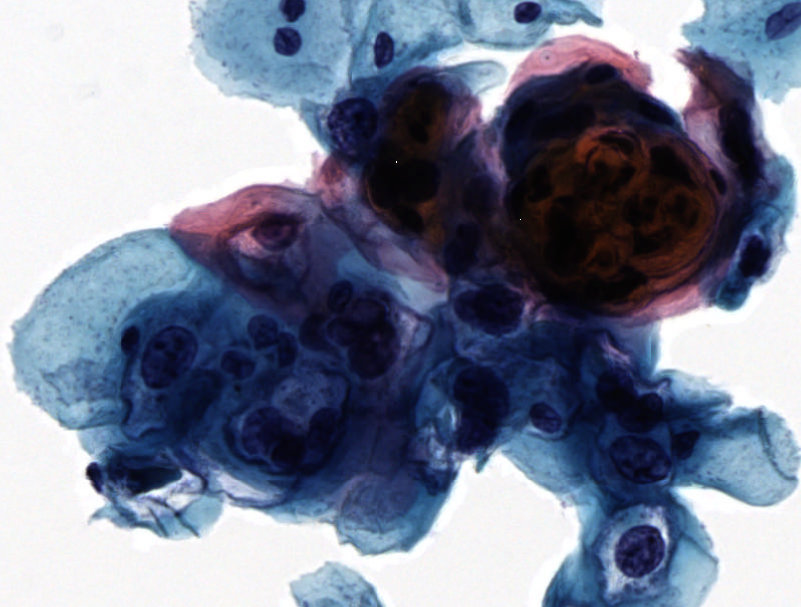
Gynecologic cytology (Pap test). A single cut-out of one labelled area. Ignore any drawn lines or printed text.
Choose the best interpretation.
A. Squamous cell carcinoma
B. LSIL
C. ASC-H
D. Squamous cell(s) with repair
B. LSIL